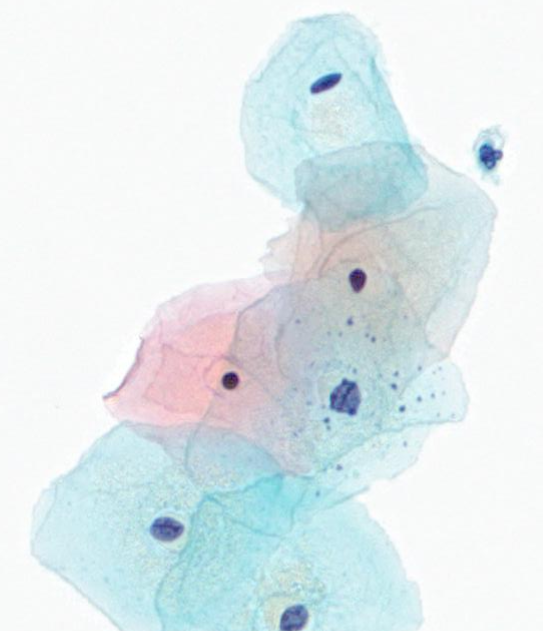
Gynecologic cytology (Pap test).
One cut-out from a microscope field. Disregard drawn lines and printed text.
Intermediate squamous cell(s). Category: normal cellular component.